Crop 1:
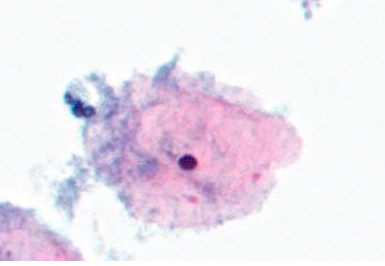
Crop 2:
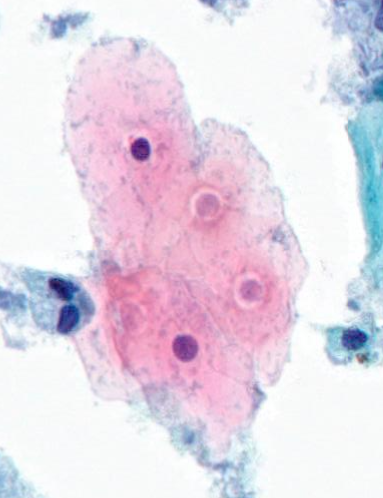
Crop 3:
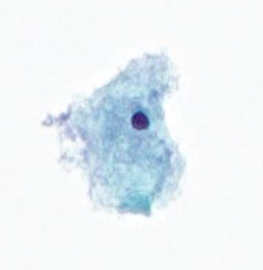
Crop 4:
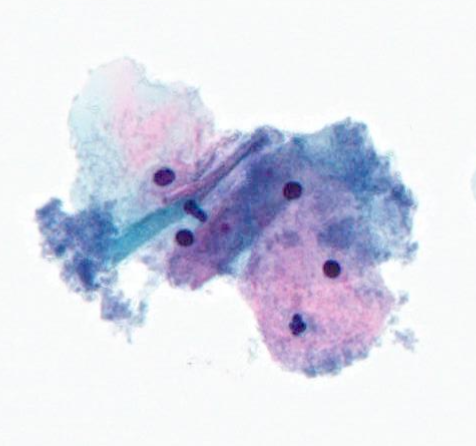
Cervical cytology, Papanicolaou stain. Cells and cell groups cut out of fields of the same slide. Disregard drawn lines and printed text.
Crop 1: superficial squamous cell(s)
Crop 2: superficial squamous cell(s)
Crop 3: Gardnerella vaginalis (shift in flora suggestive of bacterial vaginosis)
Crop 4: Gardnerella vaginalis (shift in flora suggestive of bacterial vaginosis)